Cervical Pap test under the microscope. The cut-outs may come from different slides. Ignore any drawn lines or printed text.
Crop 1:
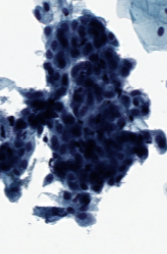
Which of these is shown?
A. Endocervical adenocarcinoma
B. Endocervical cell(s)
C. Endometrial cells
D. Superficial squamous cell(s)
B. Endocervical cell(s)
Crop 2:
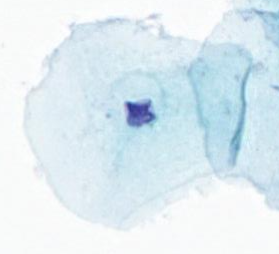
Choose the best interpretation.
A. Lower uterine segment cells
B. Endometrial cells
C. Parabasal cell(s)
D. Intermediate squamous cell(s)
D. Intermediate squamous cell(s)
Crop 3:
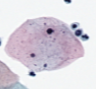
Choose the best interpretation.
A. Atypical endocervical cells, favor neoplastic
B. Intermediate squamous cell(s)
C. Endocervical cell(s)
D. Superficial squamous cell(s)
D. Superficial squamous cell(s)